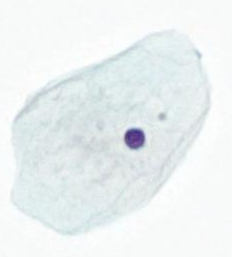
Papanicolaou-stained cervical cytology.
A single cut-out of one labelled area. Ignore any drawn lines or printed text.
Finding: superficial squamous cell(s)
Category: normal cellular component